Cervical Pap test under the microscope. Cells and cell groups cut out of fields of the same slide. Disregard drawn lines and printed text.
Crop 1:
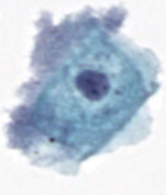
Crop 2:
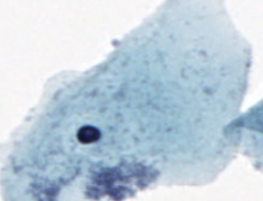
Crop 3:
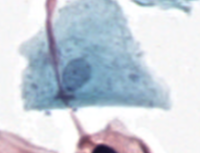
{"crop_1": "intermediate squamous cell(s)", "crop_2": "superficial squamous cell(s)", "crop_3": "intermediate squamous cell(s)"}